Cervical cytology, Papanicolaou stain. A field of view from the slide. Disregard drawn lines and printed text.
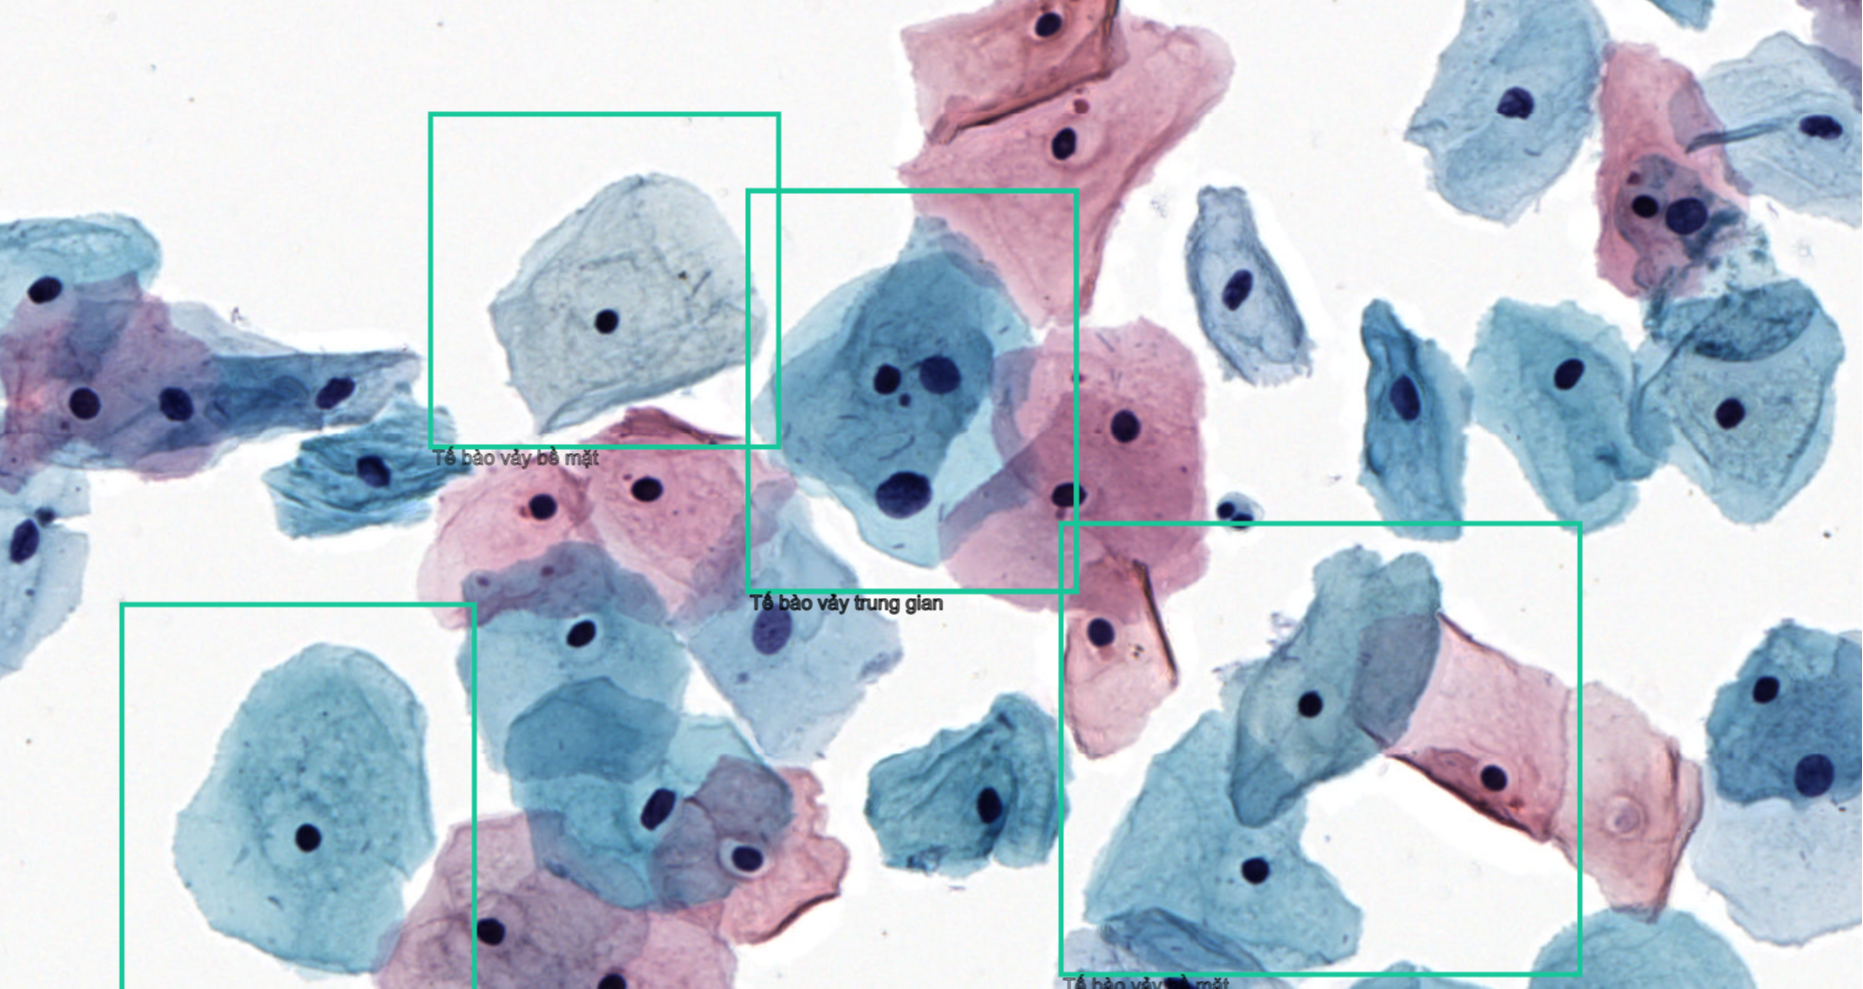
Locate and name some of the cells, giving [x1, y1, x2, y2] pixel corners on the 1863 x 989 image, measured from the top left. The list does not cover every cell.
1. Superficial squamous cell(s): [122, 605, 475, 989]
2. Superficial squamous cell(s): [495, 642, 867, 986]
3. Intermediate squamous cell(s): [749, 191, 1077, 592]
4. Superficial squamous cell(s): [1062, 524, 1580, 975]
5. Superficial squamous cell(s): [1390, 1, 1863, 305]
6. Intermediate squamous cell(s): [1683, 592, 1863, 947]